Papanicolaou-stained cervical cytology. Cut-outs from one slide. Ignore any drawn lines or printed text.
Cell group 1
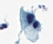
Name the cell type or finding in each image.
The finding here is low-grade squamous intraepithelial lesion (LSIL).
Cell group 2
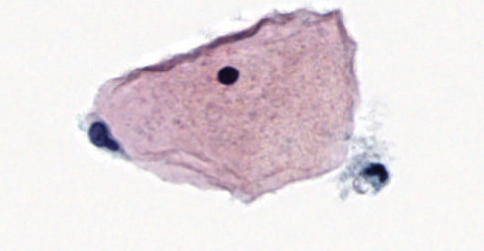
Seen here: superficial squamous cell(s) (category: normal cellular component).
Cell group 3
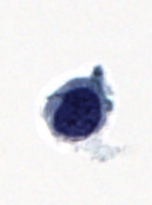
HSIL. Category: epithelial cell abnormality, squamous.
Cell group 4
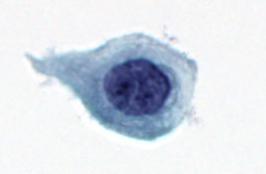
HSIL.